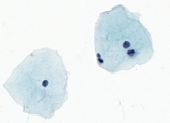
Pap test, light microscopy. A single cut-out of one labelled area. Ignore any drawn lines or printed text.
The finding here is superficial squamous cell(s).